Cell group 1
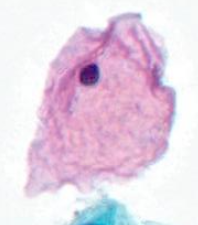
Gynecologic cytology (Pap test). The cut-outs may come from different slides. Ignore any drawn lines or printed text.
Interpretation: superficial squamous cell(s).
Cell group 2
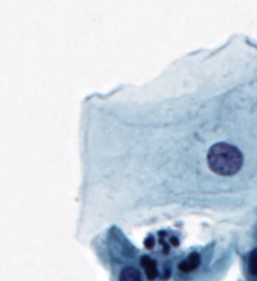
The finding here is intermediate squamous cell(s).
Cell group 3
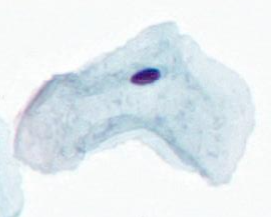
This shows superficial squamous cell(s).
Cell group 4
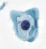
Low-grade squamous intraepithelial lesion (LSIL). Category: epithelial cell abnormality, squamous.
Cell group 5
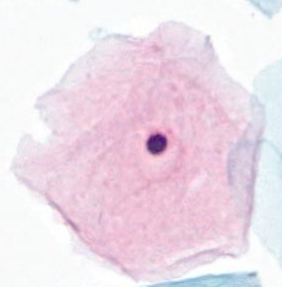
Seen here: superficial squamous cell(s) (category: normal cellular component).
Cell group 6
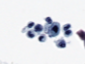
Neutrophil(s).
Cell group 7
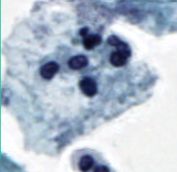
Seen here: superficial squamous cell(s) (category: normal cellular component).
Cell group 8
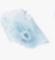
This shows squamous cell(s) with a perinuclear halo.